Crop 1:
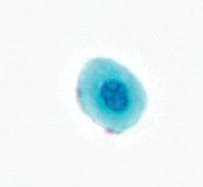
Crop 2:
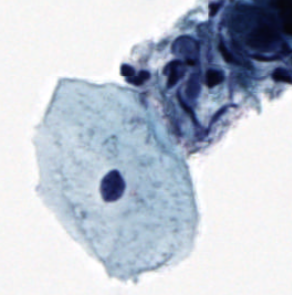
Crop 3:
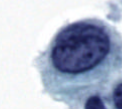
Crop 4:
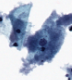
Cervical Pap test under the microscope.
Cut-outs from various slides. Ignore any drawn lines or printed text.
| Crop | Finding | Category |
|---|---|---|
| 1 | squamous metaplasia | non-neoplastic finding |
| 2 | superficial squamous cell(s) | normal cellular component |
| 3 | HSIL | epithelial cell abnormality, squamous |
| 4 | Gardnerella vaginalis | organism |